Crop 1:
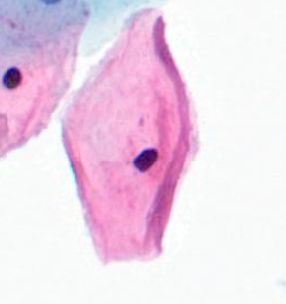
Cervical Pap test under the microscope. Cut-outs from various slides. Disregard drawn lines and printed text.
{"finding": "superficial squamous cell(s)", "category": "normal cellular component"}
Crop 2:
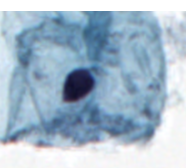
{"finding": "superficial squamous cell(s)", "category": "normal cellular component"}
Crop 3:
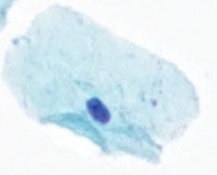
{"finding": "intermediate squamous cell(s)", "category": "normal cellular component"}
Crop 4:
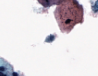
{"finding": "Trichomonas vaginalis", "category": "organism"}